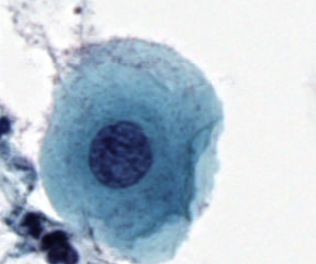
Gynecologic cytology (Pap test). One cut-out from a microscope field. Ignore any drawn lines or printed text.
Squamous metaplasia.